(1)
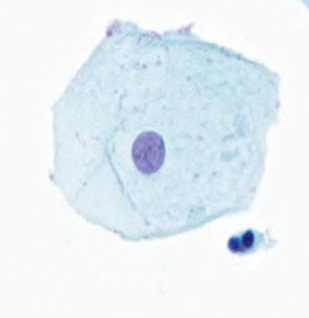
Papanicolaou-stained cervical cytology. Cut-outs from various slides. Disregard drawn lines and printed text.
{"finding": "intermediate squamous cell(s)", "category": "normal cellular component"}
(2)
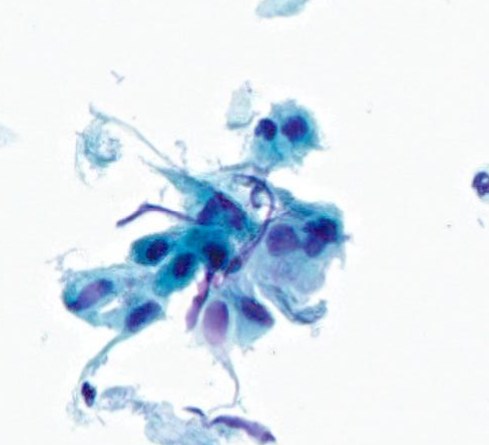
{"finding": "squamous metaplasia", "category": "non-neoplastic finding"}
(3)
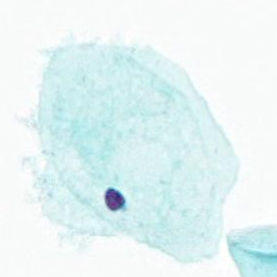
{"finding": "superficial squamous cell(s)", "category": "normal cellular component"}
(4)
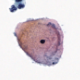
{"finding": "superficial squamous cell(s)", "category": "normal cellular component"}